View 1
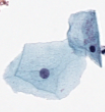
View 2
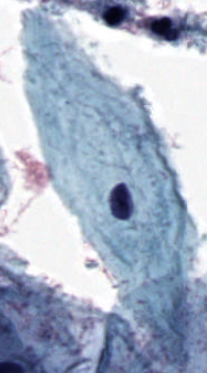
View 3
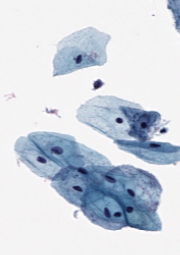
Cervical Pap test under the microscope.
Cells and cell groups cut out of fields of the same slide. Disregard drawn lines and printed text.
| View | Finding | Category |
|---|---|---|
| 1 | intermediate squamous cell(s) | normal cellular component |
| 2 | intermediate squamous cell(s) | normal cellular component |
| 3 | intermediate squamous cell(s) | normal cellular component |